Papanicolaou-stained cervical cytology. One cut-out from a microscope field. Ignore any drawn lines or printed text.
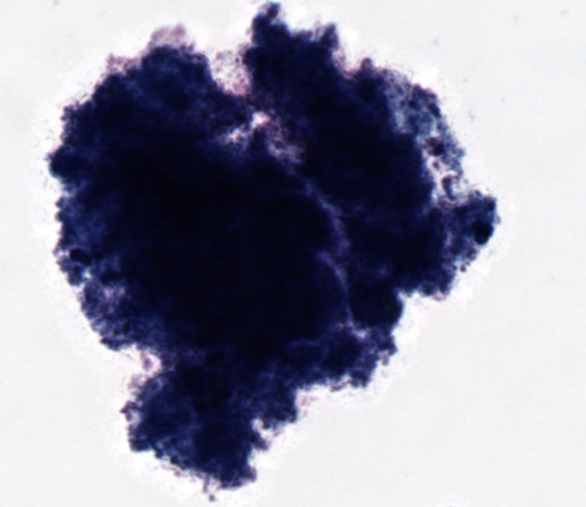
Finding: bacteria morphologically consistent with Actinomyces spp.
Category: organism